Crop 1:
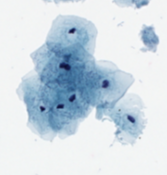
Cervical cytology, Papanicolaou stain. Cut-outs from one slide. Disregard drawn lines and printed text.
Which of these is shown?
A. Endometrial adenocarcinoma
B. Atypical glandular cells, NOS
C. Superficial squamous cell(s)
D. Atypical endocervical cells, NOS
C. Superficial squamous cell(s)
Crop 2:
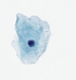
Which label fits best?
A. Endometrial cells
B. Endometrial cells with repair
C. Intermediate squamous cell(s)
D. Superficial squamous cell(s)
D. Superficial squamous cell(s)
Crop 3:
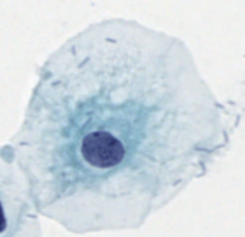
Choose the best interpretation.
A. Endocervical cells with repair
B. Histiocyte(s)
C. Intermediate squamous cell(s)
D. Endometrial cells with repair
C. Intermediate squamous cell(s)